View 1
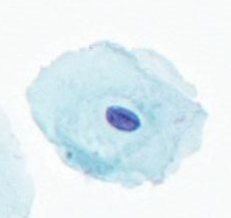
Cervical Pap test under the microscope.
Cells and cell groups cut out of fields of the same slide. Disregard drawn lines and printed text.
Finding: intermediate squamous cell(s)
Category: normal cellular component
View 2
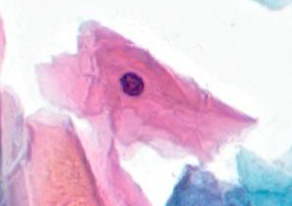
Finding: superficial squamous cell(s)
Category: normal cellular component
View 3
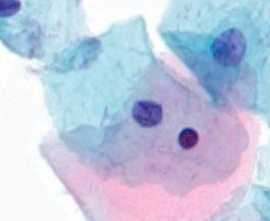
Finding: superficial squamous cell(s)
Category: normal cellular component
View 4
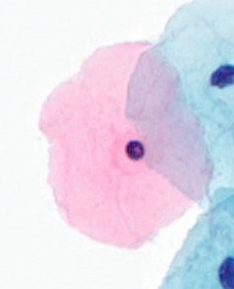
Finding: superficial squamous cell(s)
Category: normal cellular component